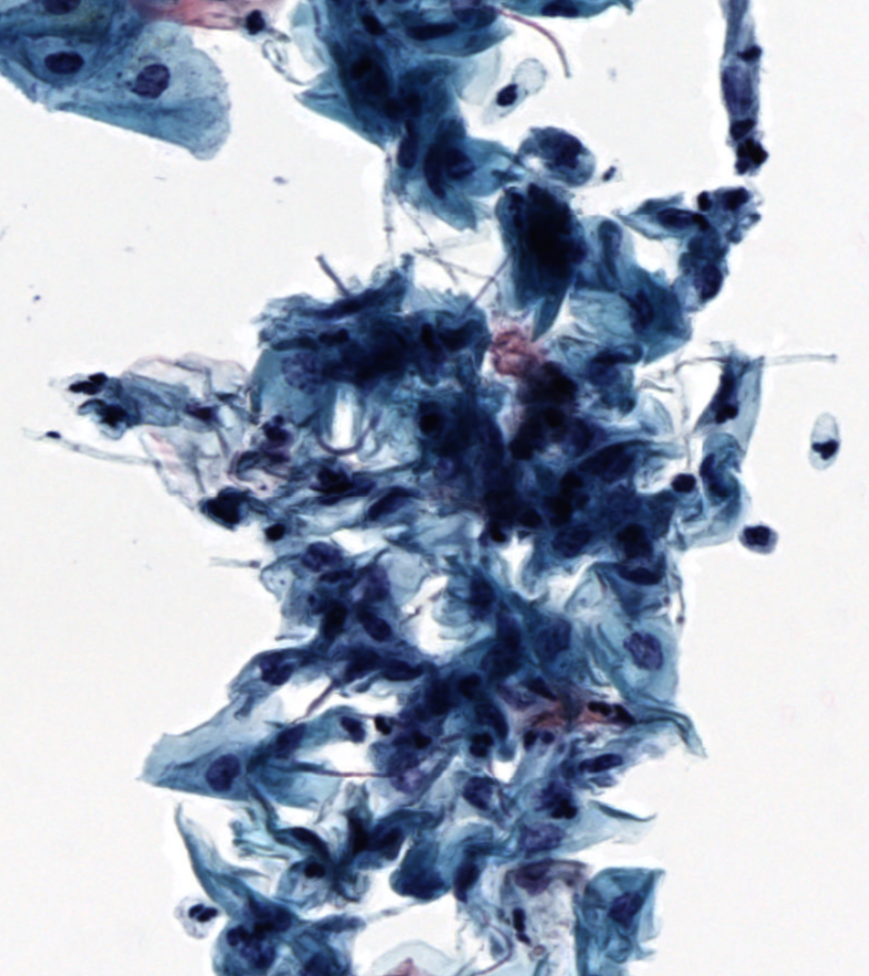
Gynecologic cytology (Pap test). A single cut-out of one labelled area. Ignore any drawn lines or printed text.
Candida spp. Category: organism.